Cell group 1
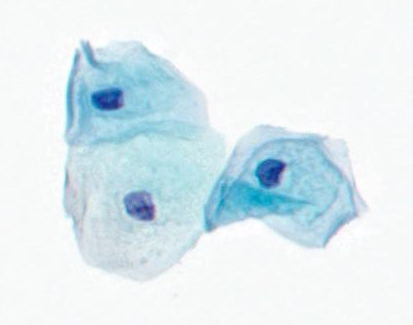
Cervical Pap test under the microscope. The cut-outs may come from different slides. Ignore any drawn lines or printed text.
{"finding": "intermediate squamous cell(s)", "category": "normal cellular component"}
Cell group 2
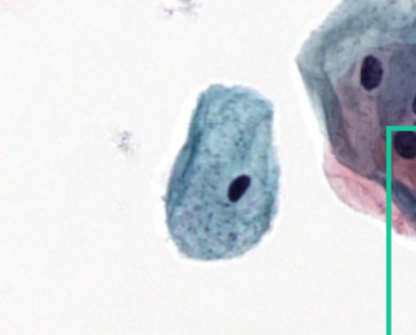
{"finding": "intermediate squamous cell(s)", "category": "normal cellular component"}
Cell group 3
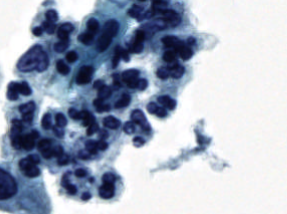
{"finding": "neutrophil(s)"}